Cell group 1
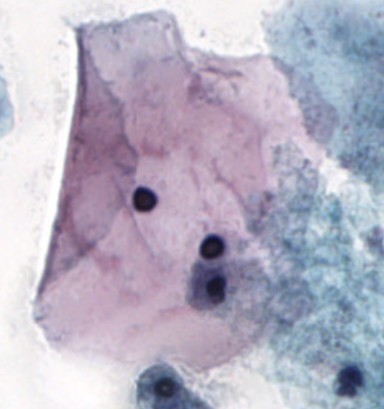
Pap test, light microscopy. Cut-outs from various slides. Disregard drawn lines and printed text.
Finding: superficial squamous cell(s)
Category: normal cellular component
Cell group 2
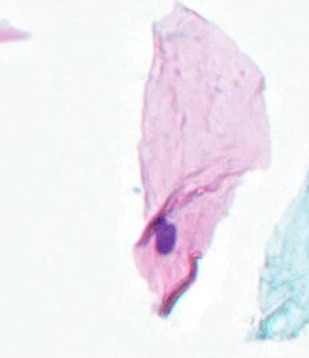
Finding: superficial squamous cell(s)
Category: normal cellular component
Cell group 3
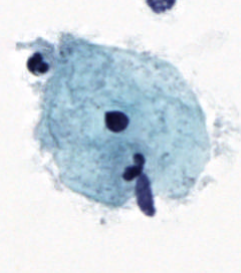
Finding: superficial squamous cell(s)
Category: normal cellular component
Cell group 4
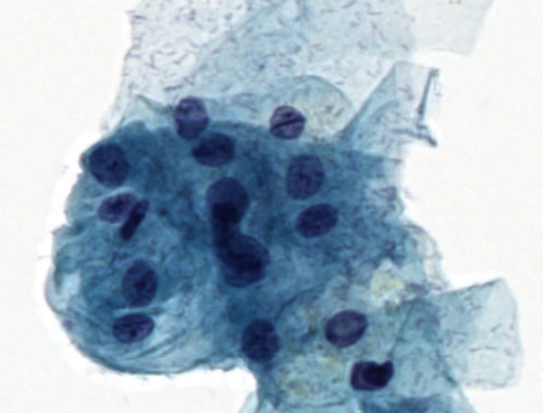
Finding: intermediate squamous cell(s)
Category: normal cellular component
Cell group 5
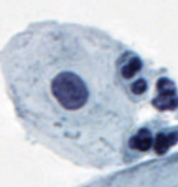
Finding: intermediate squamous cell(s)
Category: normal cellular component
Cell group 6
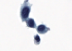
Finding: endocervical cell(s)
Category: normal cellular component